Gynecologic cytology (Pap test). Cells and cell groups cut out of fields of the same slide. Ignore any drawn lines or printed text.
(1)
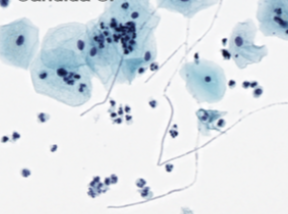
Seen here: fungal organisms morphologically consistent with Candida spp. (category: organism).
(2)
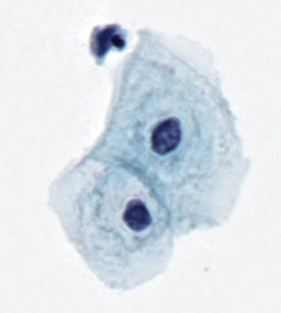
This shows superficial squamous cell(s).
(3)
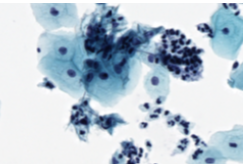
Read as fungal organisms morphologically consistent with Candida spp.
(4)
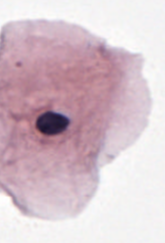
This shows superficial squamous cell(s).
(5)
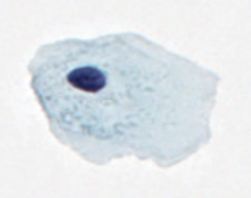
Superficial squamous cell(s). Category: normal cellular component.